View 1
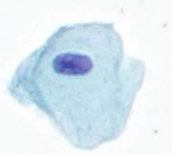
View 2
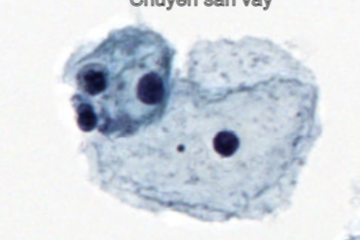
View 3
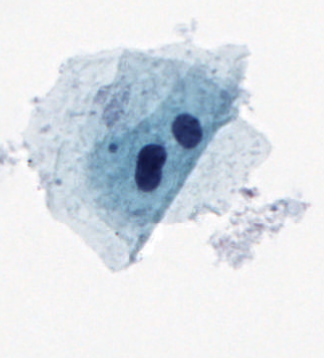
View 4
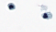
Cervical cytology, Papanicolaou stain.
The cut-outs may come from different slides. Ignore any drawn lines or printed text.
{"view_1": "intermediate squamous cell(s)", "view_2": "intermediate squamous cell(s)", "view_3": "intermediate squamous cell(s)", "view_4": "neutrophil(s)"}